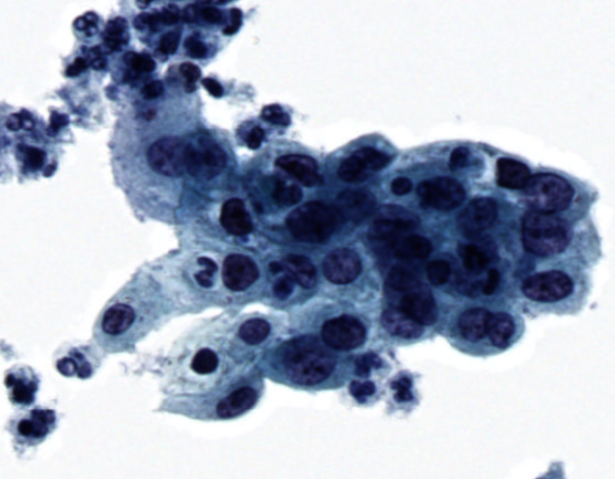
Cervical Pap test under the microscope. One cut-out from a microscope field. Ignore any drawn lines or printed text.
This shows high-grade squamous intraepithelial lesion (HSIL).